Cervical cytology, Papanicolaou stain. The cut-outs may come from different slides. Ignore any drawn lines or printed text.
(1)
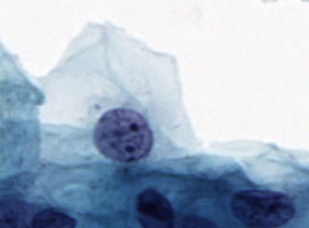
{"finding": "ASC-US", "category": "epithelial cell abnormality, squamous"}
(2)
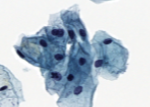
{"finding": "intermediate squamous cell(s)", "category": "normal cellular component"}
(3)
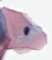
{"finding": "superficial squamous cell(s)", "category": "normal cellular component"}